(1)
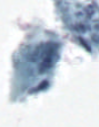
Pap test, light microscopy.
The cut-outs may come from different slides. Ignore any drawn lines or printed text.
Interpretation: Trichomonas vaginalis.
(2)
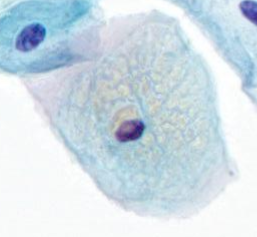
Interpretation: intermediate squamous cell(s).
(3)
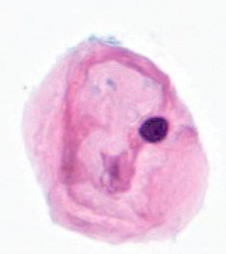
Read as superficial squamous cell(s).
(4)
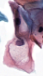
This shows LSIL.